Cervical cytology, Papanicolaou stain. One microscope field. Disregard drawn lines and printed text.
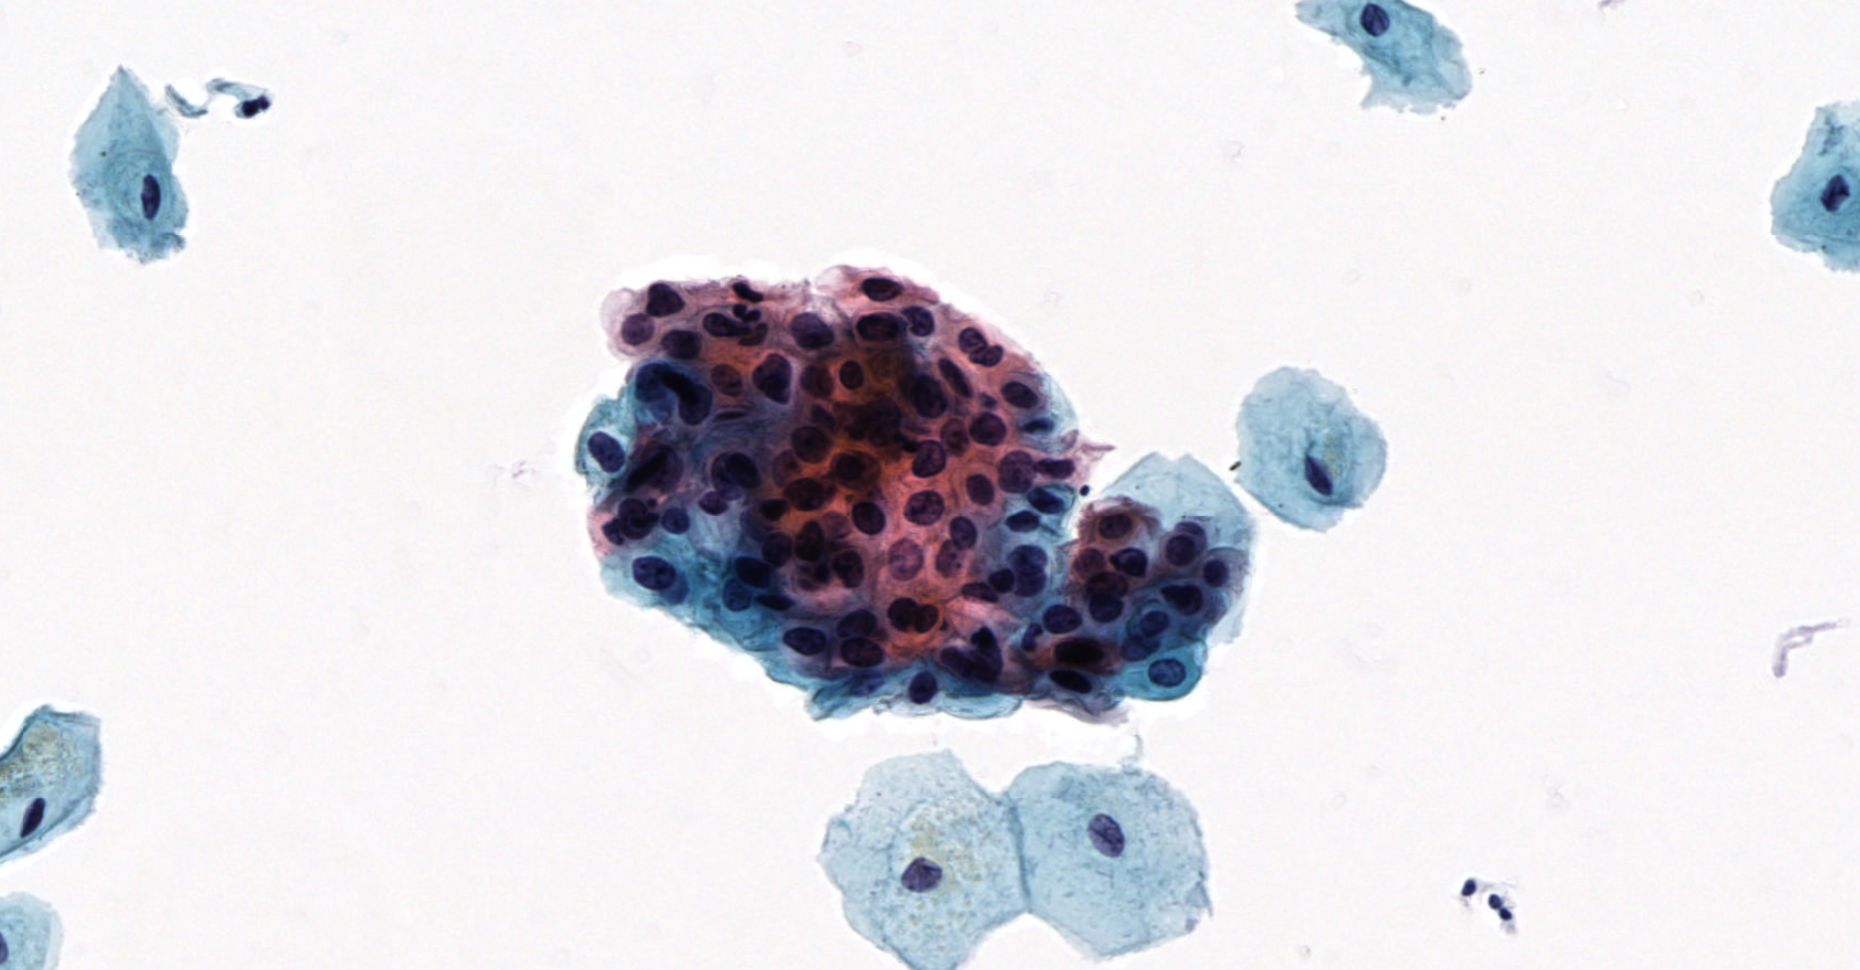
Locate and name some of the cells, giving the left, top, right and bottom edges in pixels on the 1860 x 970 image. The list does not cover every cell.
1. Intermediate squamous cell(s): left=0, top=14, right=238, bottom=287
2. High-grade squamous intraepithelial lesion (HSIL): left=518, top=256, right=1261, bottom=744
3. Intermediate squamous cell(s): left=800, top=735, right=1259, bottom=970
4. Intermediate squamous cell(s): left=1259, top=0, right=1560, bottom=150